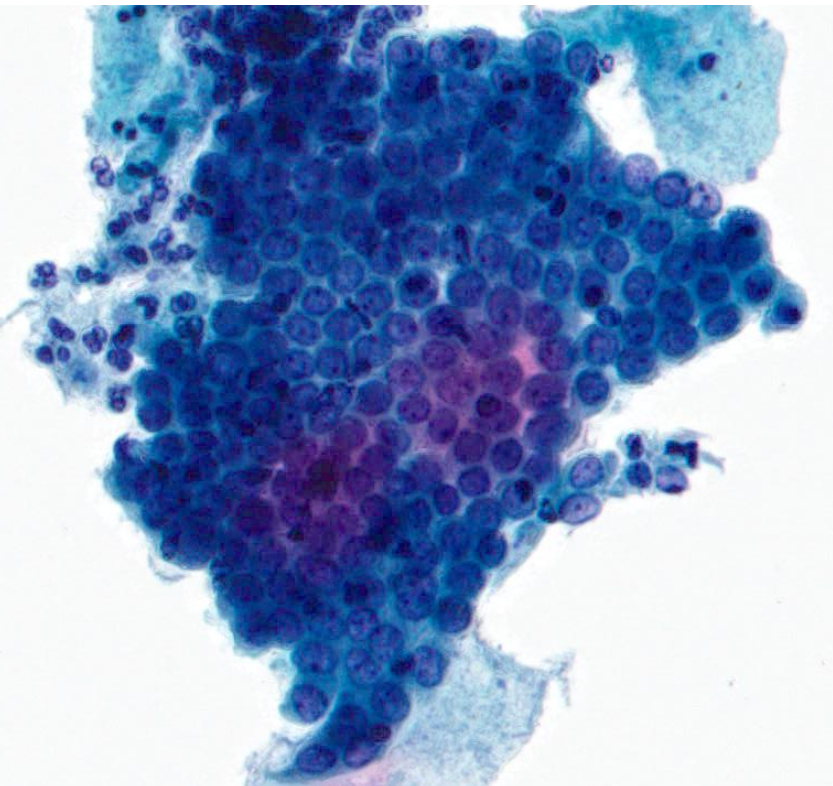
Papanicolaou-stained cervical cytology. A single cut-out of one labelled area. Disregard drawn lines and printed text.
Read as endocervical glandular cell(s).